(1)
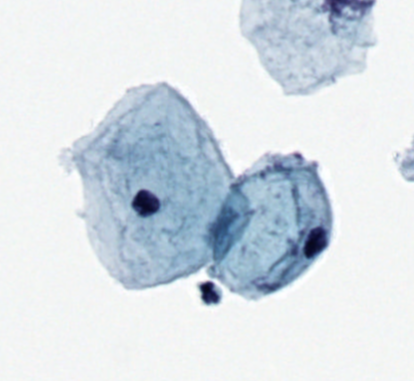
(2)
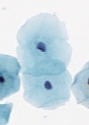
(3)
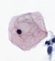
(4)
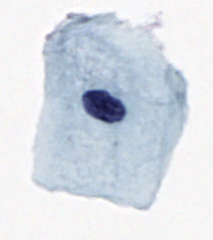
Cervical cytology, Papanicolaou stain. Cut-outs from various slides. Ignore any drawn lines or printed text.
Image 1: intermediate squamous cell(s)
Image 2: intermediate squamous cell(s)
Image 3: superficial squamous cell(s)
Image 4: intermediate squamous cell(s)